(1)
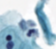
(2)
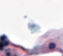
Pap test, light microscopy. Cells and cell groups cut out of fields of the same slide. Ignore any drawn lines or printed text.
{"image_1": "Trichomonas vaginalis", "image_2": "Trichomonas vaginalis"}